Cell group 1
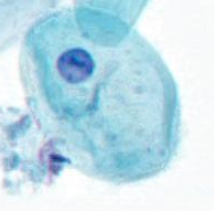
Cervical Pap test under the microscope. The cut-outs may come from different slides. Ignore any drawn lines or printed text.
Finding: intermediate squamous cell(s)
Category: normal cellular component
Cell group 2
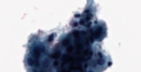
Finding: parabasal cell(s)
Category: normal cellular component
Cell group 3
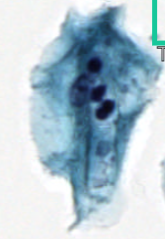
Finding: superficial squamous cell(s)
Category: normal cellular component